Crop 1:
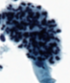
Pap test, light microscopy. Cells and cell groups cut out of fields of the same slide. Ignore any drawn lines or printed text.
This shows polymorphonuclear neutrophil(s).
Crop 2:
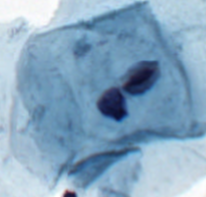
This shows superficial squamous cell(s).
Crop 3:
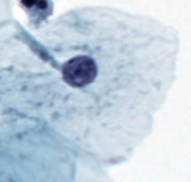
Read as intermediate squamous cell(s).
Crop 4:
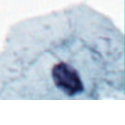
Intermediate squamous cell(s). Category: normal cellular component.
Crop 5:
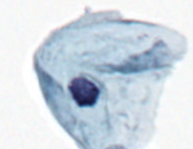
Intermediate squamous cell(s). Category: normal cellular component.
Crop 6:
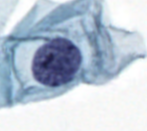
Interpretation: atypical squamous cells of undetermined significance (ASC-US).
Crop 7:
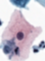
Superficial squamous cell(s).
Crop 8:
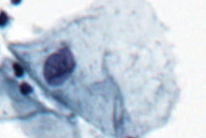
Read as intermediate squamous cell(s).